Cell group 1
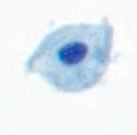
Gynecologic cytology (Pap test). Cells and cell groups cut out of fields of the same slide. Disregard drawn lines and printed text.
Finding: parabasal cell(s)
Category: normal cellular component
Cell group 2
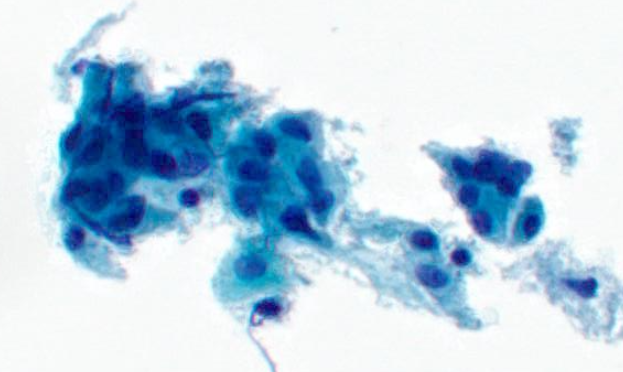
Finding: parabasal cell(s)
Category: normal cellular component
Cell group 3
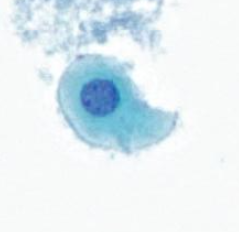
Finding: parabasal cell(s)
Category: normal cellular component
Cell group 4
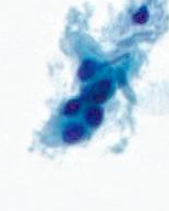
Finding: parabasal cell(s)
Category: normal cellular component
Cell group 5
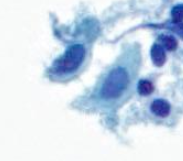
Finding: parabasal cell(s)
Category: normal cellular component
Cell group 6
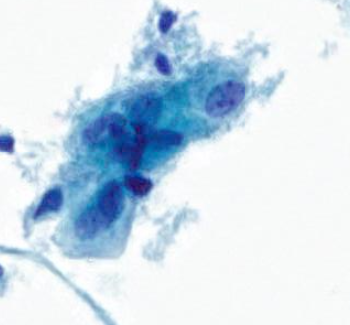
Finding: parabasal cell(s)
Category: normal cellular component